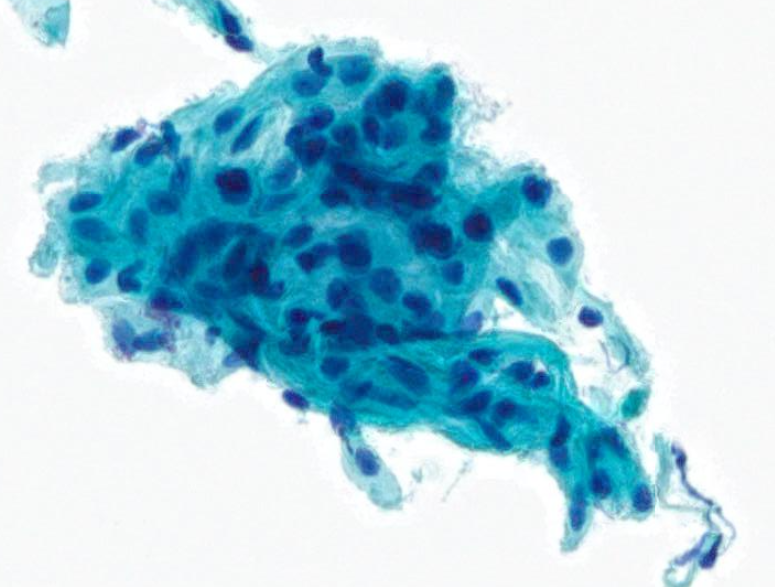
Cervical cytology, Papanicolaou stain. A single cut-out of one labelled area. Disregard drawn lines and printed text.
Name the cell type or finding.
Seen here: squamous metaplasia (category: non-neoplastic finding).